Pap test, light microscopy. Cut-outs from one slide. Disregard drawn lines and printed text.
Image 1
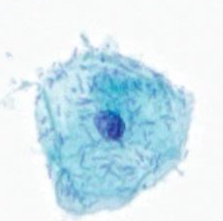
Read as intermediate squamous cell(s).
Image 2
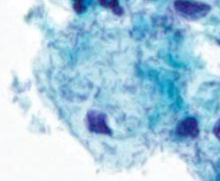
Interpretation: superficial squamous cell(s).
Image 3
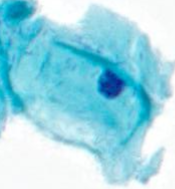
Interpretation: superficial squamous cell(s).
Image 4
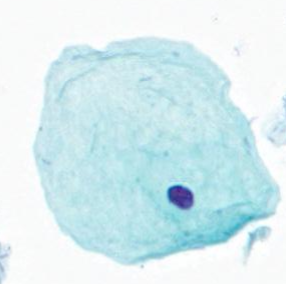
This shows superficial squamous cell(s).